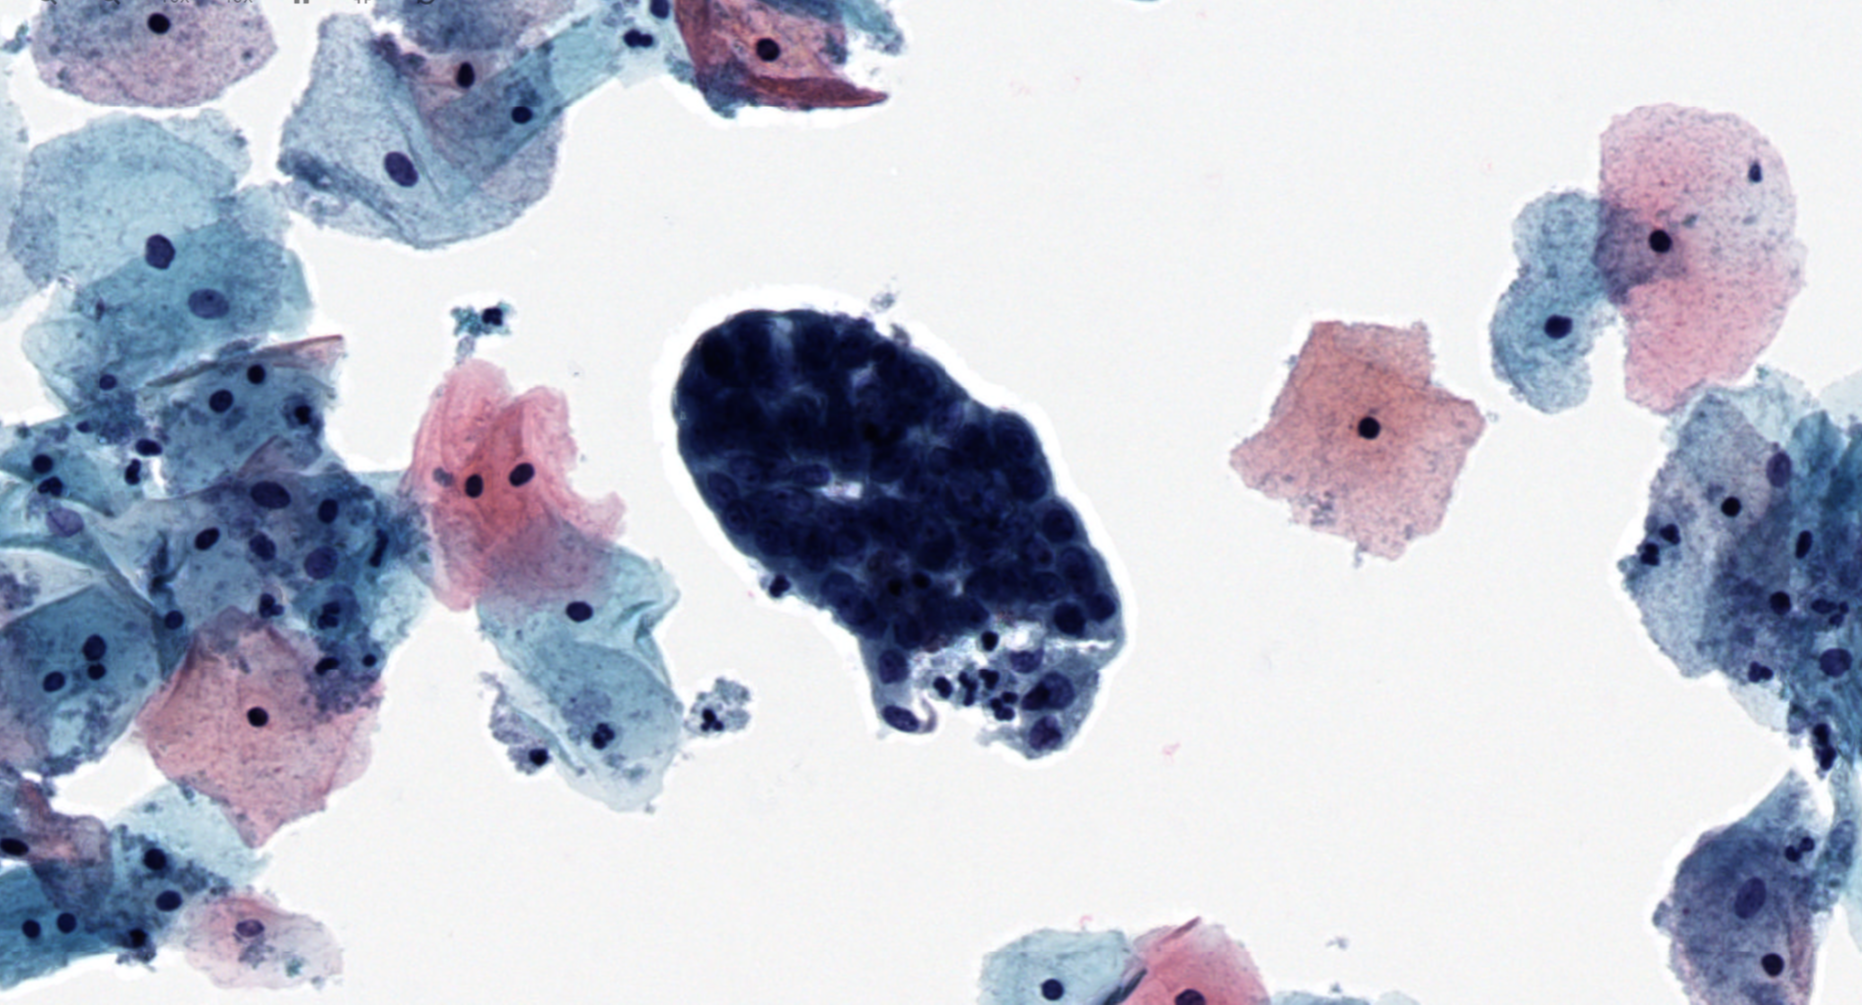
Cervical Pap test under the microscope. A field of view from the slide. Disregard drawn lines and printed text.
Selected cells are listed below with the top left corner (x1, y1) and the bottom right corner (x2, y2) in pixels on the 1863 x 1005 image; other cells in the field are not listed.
1. Endometrial cells: x1=661, y1=278, x2=1164, y2=771
2. Superficial squamous cell(s): x1=1215, y1=289, x2=1490, y2=552